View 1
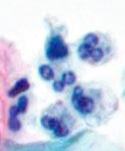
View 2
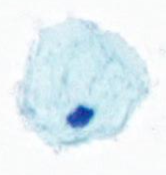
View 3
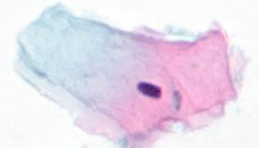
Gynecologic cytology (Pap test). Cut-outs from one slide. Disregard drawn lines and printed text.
View 1: neutrophil(s)
View 2: intermediate squamous cell(s)
View 3: superficial squamous cell(s)